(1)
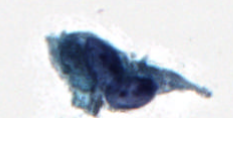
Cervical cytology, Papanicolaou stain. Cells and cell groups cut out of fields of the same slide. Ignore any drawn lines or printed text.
{"finding": "HSIL", "category": "epithelial cell abnormality, squamous"}
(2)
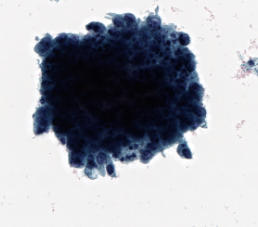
{"finding": "HSIL", "category": "epithelial cell abnormality, squamous"}
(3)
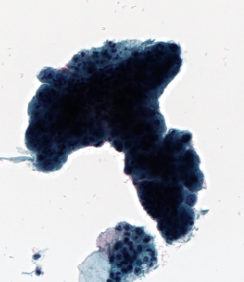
{"finding": "HSIL", "category": "epithelial cell abnormality, squamous"}